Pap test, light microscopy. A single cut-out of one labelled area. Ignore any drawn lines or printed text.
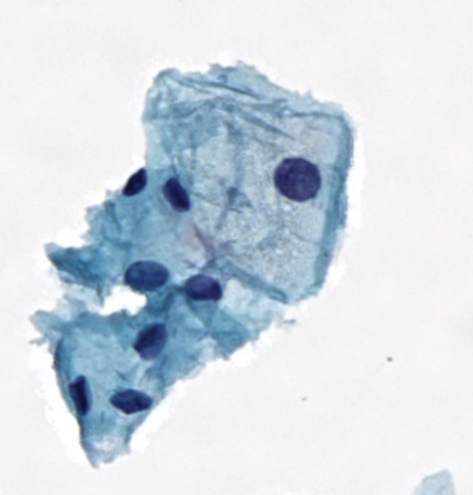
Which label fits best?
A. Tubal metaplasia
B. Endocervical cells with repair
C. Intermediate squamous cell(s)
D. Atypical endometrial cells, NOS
C. Intermediate squamous cell(s)